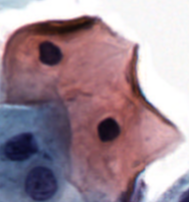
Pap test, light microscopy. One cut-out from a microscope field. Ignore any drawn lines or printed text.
Read as atypical squamous cells of undetermined significance (ASC-US).